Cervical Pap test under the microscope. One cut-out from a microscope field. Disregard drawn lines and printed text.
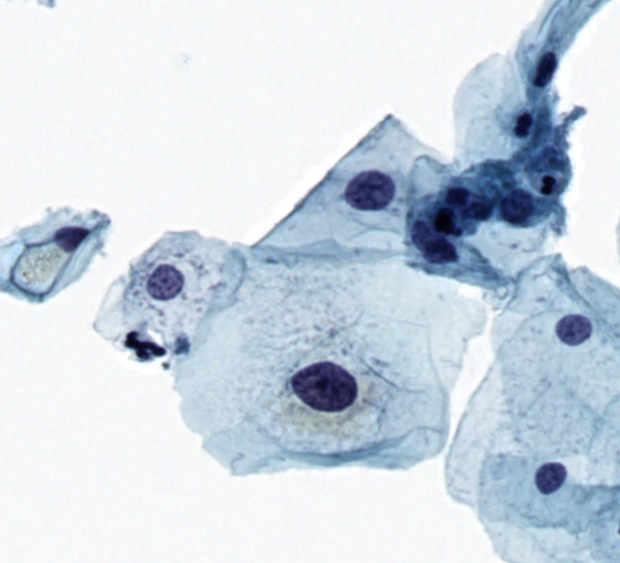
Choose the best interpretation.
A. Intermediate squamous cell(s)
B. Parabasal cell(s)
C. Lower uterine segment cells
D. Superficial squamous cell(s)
A. Intermediate squamous cell(s)